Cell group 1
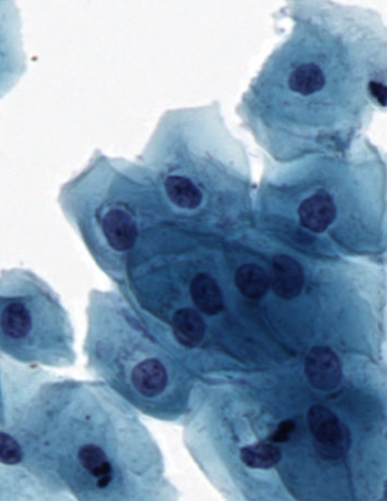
Pap test, light microscopy.
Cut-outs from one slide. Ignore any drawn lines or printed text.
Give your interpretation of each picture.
Intermediate squamous cell(s).
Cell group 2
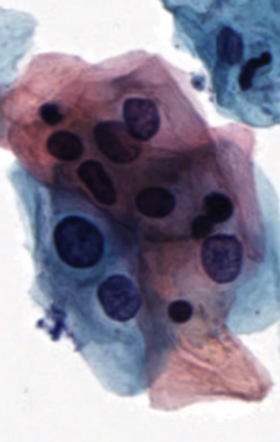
LSIL. Category: epithelial cell abnormality, squamous.
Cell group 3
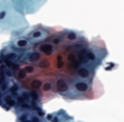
Seen here: LSIL (category: epithelial cell abnormality, squamous).
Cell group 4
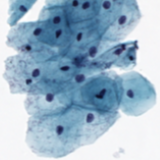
Superficial squamous cell(s). Category: normal cellular component.
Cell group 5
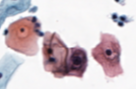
Interpretation: atypical squamous cells of undetermined significance (ASC-US).